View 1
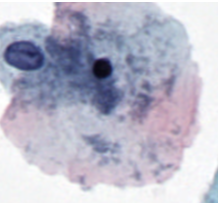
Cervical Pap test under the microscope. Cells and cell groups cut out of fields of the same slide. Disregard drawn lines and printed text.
Seen here: superficial squamous cell(s) (category: normal cellular component).
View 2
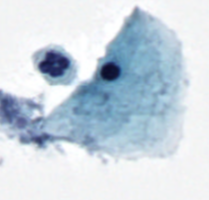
Seen here: superficial squamous cell(s) (category: normal cellular component).
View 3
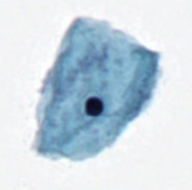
Superficial squamous cell(s). Category: normal cellular component.